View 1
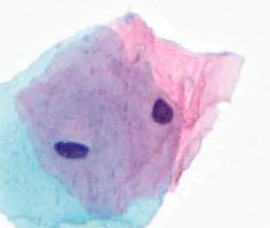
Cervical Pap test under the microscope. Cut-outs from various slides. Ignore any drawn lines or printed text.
This shows superficial squamous cell(s).
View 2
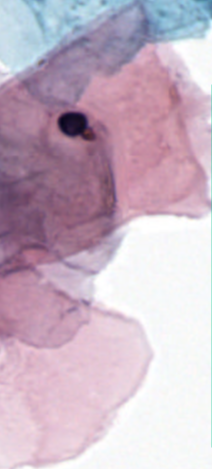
The finding here is superficial squamous cell(s).
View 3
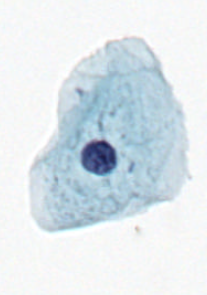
Seen here: intermediate squamous cell(s) (category: normal cellular component).
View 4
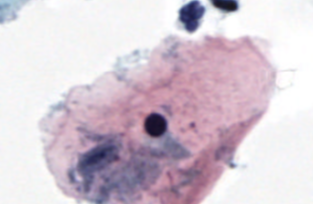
Superficial squamous cell(s). Category: normal cellular component.